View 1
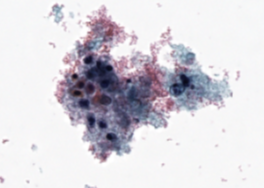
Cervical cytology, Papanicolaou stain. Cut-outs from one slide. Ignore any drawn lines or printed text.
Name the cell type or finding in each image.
Interpretation: squamous cell carcinoma.
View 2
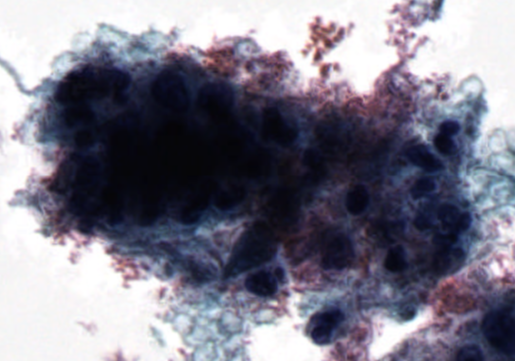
Interpretation: squamous cell carcinoma.
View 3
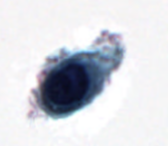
This shows atypical squamous cells, cannot exclude HSIL (ASC-H).
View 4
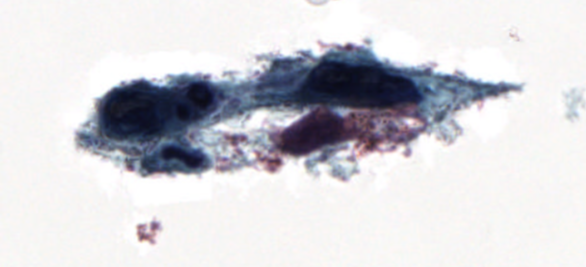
Seen here: squamous cell carcinoma (category: epithelial cell abnormality, squamous).